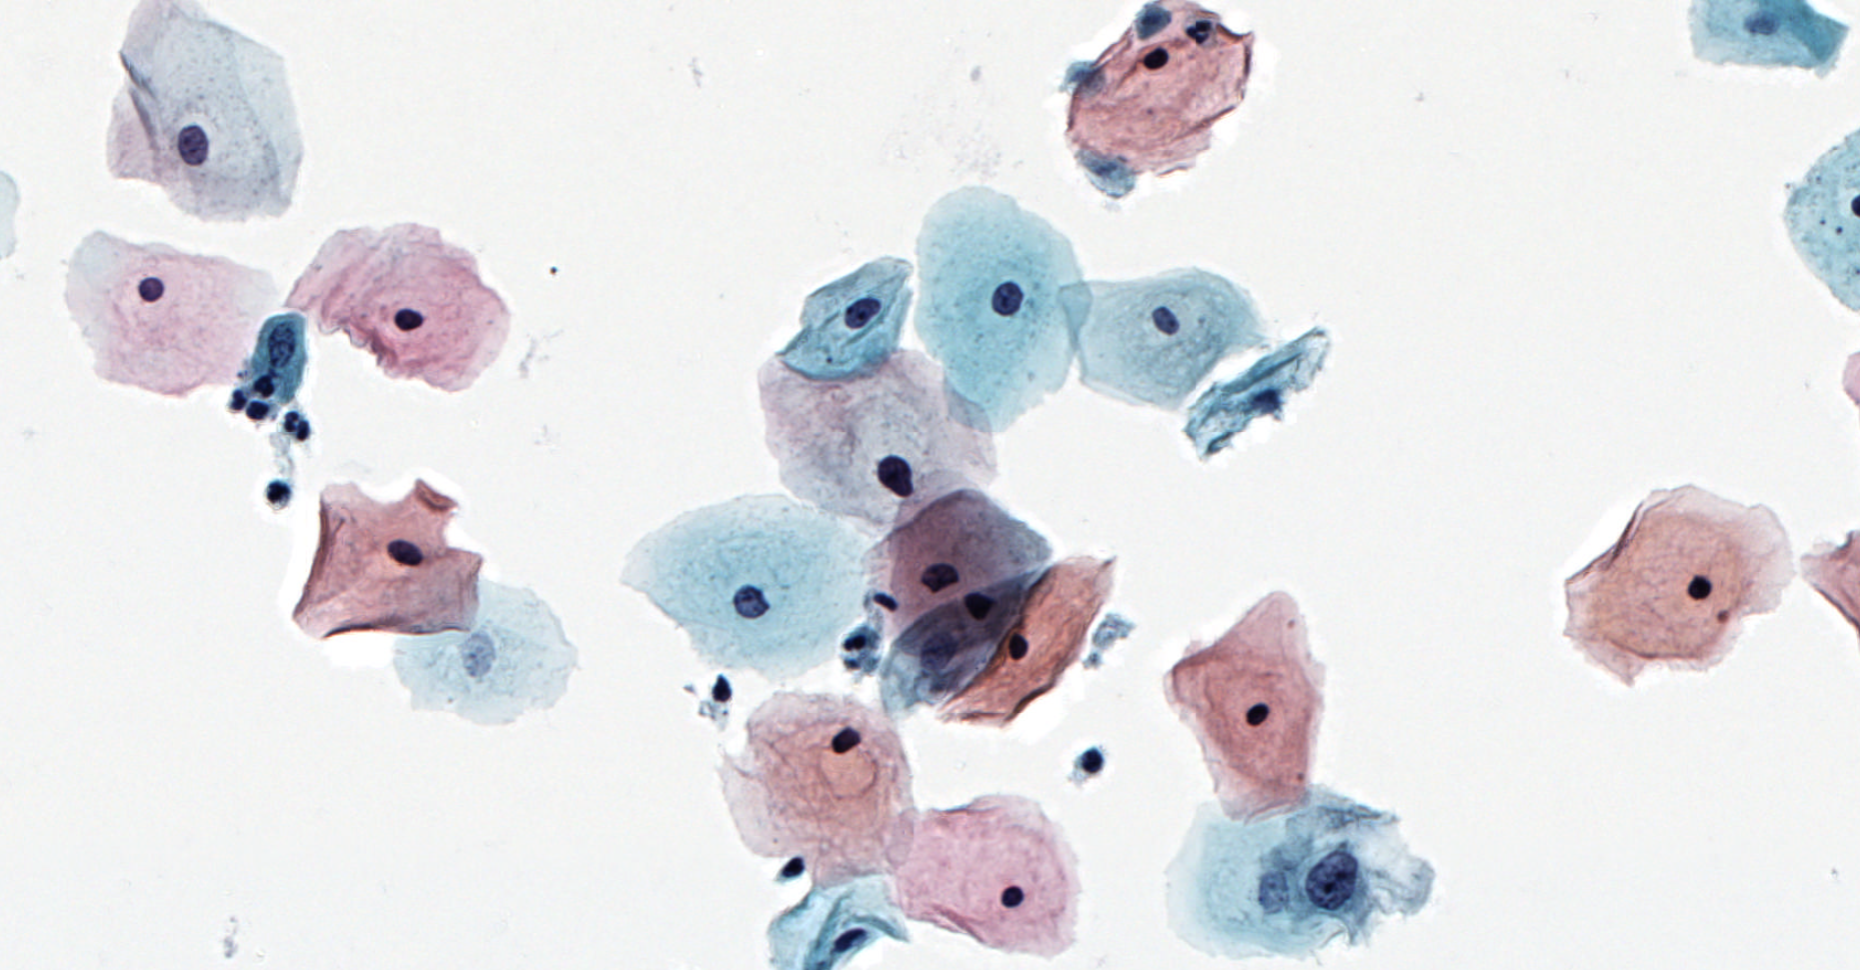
Cervical cytology, Papanicolaou stain.
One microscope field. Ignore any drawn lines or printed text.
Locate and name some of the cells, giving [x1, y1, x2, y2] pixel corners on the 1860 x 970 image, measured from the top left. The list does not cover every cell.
- [717, 296, 1140, 674]: intermediate squamous cell(s)